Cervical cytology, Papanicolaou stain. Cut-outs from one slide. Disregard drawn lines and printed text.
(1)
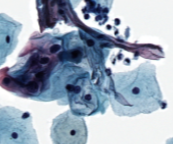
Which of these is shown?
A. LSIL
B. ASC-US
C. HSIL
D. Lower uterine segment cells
A. LSIL
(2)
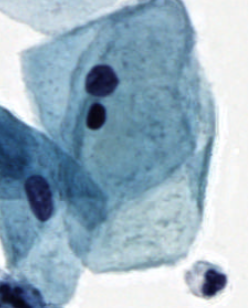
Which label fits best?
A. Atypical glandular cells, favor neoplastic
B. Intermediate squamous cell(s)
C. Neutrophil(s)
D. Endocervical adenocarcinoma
B. Intermediate squamous cell(s)